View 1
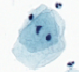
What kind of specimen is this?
Pap test, light microscopy.
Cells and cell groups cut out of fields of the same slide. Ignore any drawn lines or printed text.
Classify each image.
Intermediate squamous cell(s). Category: normal cellular component.
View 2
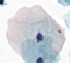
Interpretation: superficial squamous cell(s).
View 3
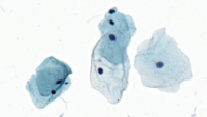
This shows intermediate squamous cell(s).
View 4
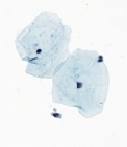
Superficial squamous cell(s).